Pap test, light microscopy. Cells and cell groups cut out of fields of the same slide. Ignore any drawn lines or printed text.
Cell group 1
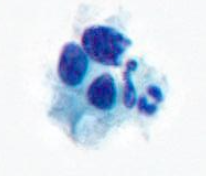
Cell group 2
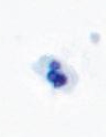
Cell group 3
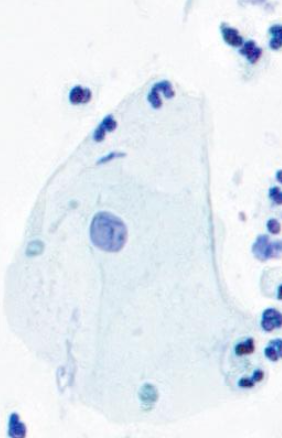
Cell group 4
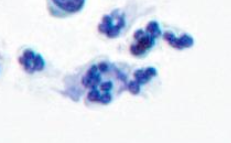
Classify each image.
Cell group 1: adenocarcinoma in situ
Cell group 2: neutrophil(s)
Cell group 3: intermediate squamous cell(s)
Cell group 4: neutrophil(s)